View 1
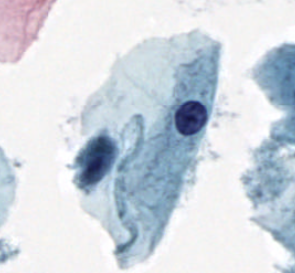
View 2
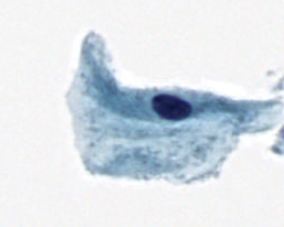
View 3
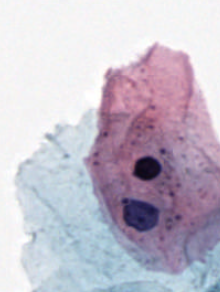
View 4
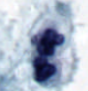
Cervical Pap test under the microscope.
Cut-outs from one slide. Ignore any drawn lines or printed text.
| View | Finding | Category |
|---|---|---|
| 1 | intermediate squamous cell(s) | normal cellular component |
| 2 | Gardnerella vaginalis | organism |
| 3 | Gardnerella vaginalis | organism |
| 4 | polymorphonuclear neutrophil(s) | - |